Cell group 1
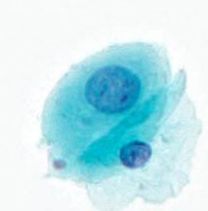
Pap test, light microscopy.
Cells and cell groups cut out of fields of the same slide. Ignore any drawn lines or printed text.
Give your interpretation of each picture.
Squamous metaplasia. Category: non-neoplastic finding.
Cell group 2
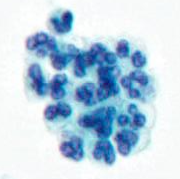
Neutrophil(s).
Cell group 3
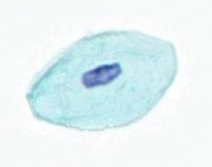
Intermediate squamous cell(s).
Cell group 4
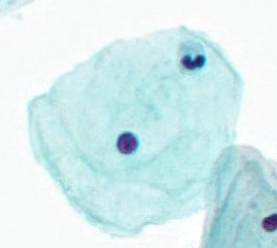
Interpretation: superficial squamous cell(s).
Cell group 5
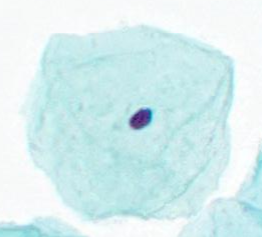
Superficial squamous cell(s).